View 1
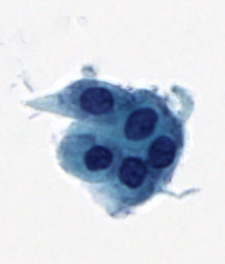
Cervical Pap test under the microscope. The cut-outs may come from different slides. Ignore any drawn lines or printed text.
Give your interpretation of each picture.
Seen here: squamous metaplasia (category: non-neoplastic finding).
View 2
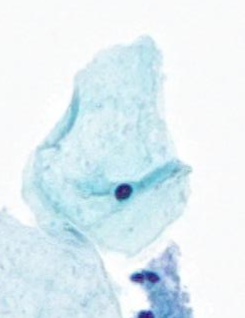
Seen here: superficial squamous cell(s) (category: normal cellular component).
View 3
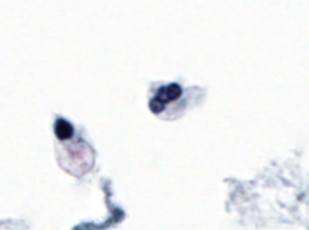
Read as neutrophil(s).
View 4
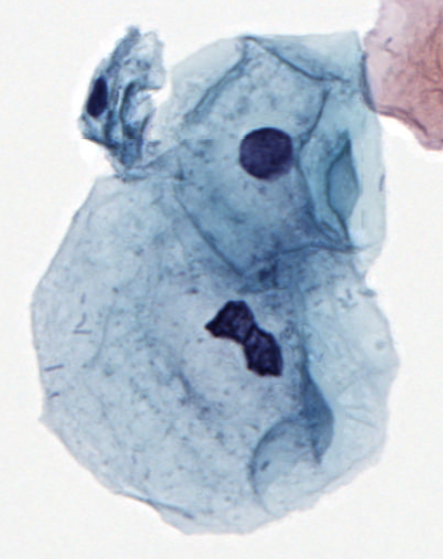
Seen here: intermediate squamous cell(s) (category: normal cellular component).